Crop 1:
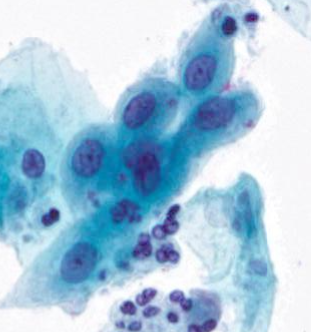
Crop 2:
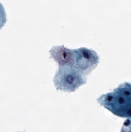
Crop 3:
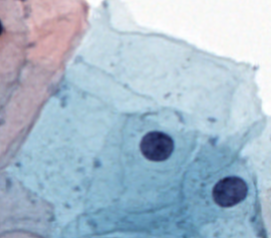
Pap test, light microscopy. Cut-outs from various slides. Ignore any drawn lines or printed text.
Crop 1: squamous metaplasia
Crop 2: Trichomonas vaginalis
Crop 3: intermediate squamous cell(s)